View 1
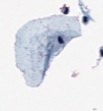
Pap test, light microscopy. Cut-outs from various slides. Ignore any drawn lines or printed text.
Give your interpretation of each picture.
Interpretation: intermediate squamous cell(s).
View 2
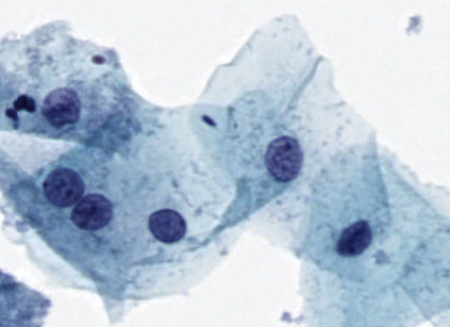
Seen here: Candida spp. (category: organism).
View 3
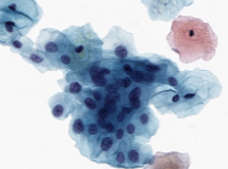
Intermediate squamous cell(s).
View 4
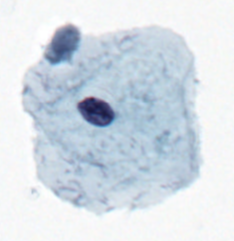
The finding here is intermediate squamous cell(s).
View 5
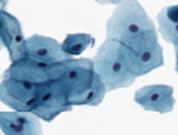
Seen here: intermediate squamous cell(s) (category: normal cellular component).
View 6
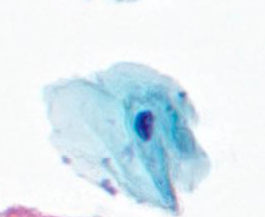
Read as intermediate squamous cell(s).